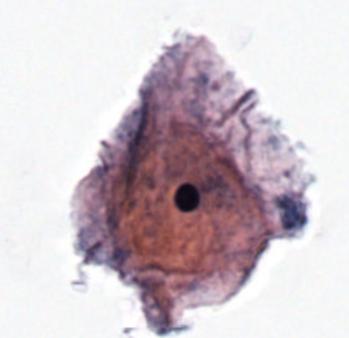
Cervical Pap test under the microscope.
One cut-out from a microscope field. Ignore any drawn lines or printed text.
Finding: superficial squamous cell(s)
Category: normal cellular component